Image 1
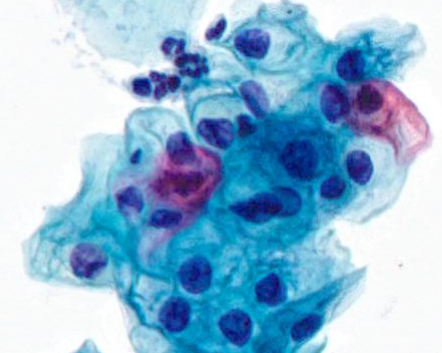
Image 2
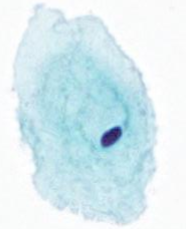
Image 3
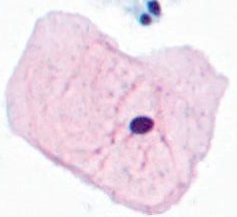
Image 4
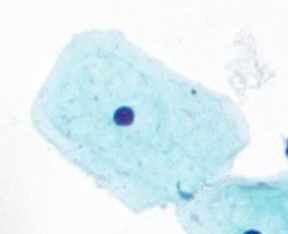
Cervical cytology, Papanicolaou stain.
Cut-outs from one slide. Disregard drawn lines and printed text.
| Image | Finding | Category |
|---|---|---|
| 1 | ASC-US | epithelial cell abnormality, squamous |
| 2 | superficial squamous cell(s) | normal cellular component |
| 3 | superficial squamous cell(s) | normal cellular component |
| 4 | intermediate squamous cell(s) | normal cellular component |